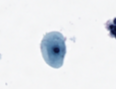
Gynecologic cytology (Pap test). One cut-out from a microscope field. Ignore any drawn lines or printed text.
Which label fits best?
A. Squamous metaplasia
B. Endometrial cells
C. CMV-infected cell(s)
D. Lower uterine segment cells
A. Squamous metaplasia